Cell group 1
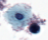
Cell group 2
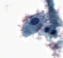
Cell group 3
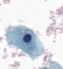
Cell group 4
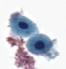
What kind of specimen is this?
Papanicolaou-stained cervical cytology.
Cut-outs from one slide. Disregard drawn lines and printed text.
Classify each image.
Cell group 1: squamous metaplasia
Cell group 2: squamous metaplasia
Cell group 3: squamous metaplasia
Cell group 4: squamous metaplasia